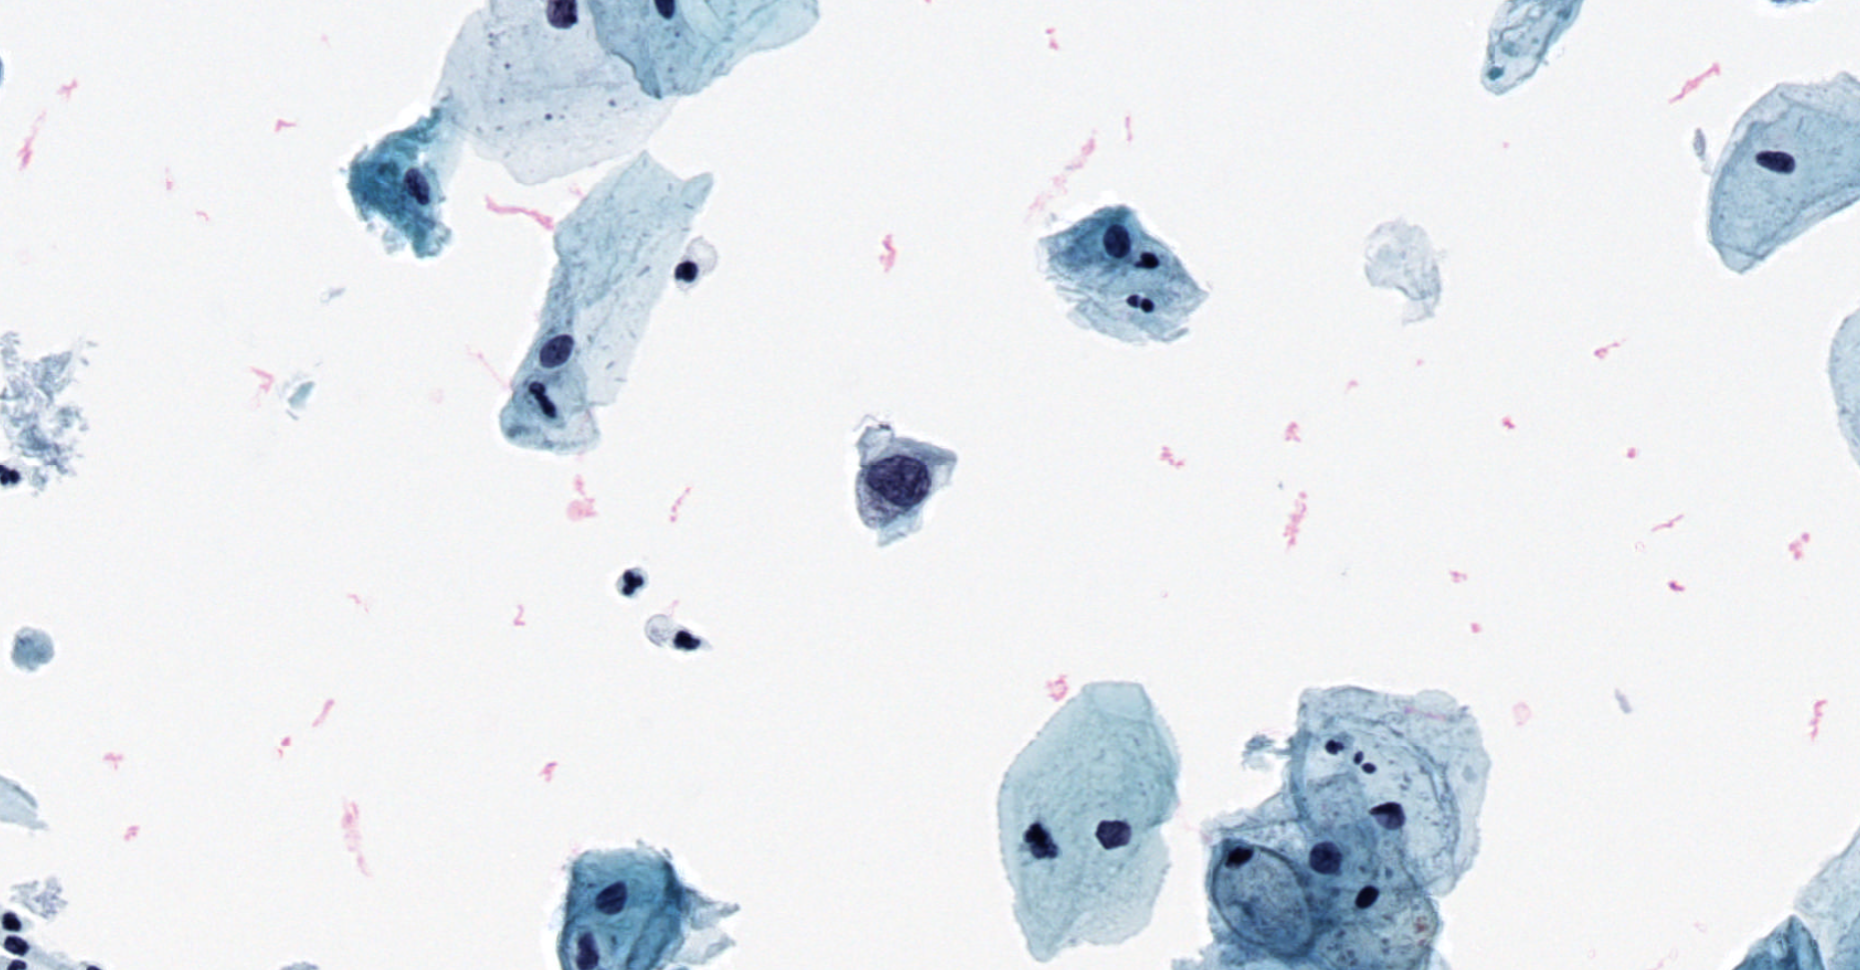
Papanicolaou-stained cervical cytology.
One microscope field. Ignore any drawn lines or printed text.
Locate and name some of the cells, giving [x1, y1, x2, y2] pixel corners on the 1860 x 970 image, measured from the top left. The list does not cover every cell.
Intermediate squamous cell(s) at [310, 12, 802, 556]
Atypical squamous cells, cannot exclude HSIL (ASC-H) at [743, 396, 1018, 560]
Intermediate squamous cell(s) at [918, 678, 1213, 970]
Intermediate squamous cell(s) at [979, 154, 1261, 425]
Intermediate squamous cell(s) at [1237, 630, 1574, 970]